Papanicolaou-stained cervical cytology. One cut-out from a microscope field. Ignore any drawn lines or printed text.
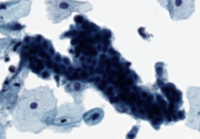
Parabasal cell(s). Category: normal cellular component.